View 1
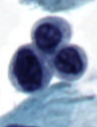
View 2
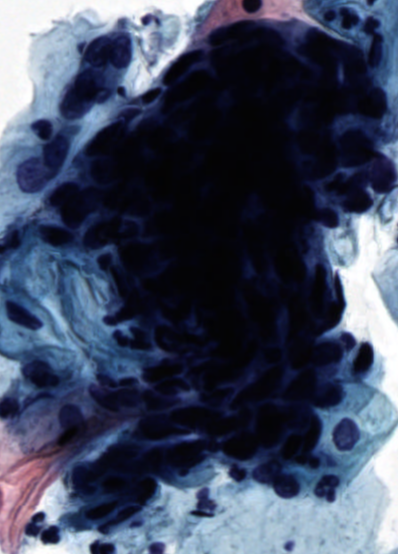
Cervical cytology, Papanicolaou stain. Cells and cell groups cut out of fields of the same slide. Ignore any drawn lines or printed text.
View 1: high-grade squamous intraepithelial lesion (HSIL)
View 2: atypical squamous cells, cannot exclude HSIL (ASC-H)